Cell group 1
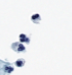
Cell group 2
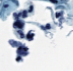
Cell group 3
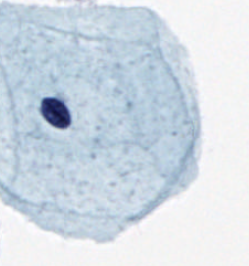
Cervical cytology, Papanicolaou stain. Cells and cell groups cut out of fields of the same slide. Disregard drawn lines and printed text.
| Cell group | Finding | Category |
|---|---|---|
| 1 | polymorphonuclear neutrophil(s) | - |
| 2 | polymorphonuclear neutrophil(s) | - |
| 3 | intermediate squamous cell(s) | normal cellular component |